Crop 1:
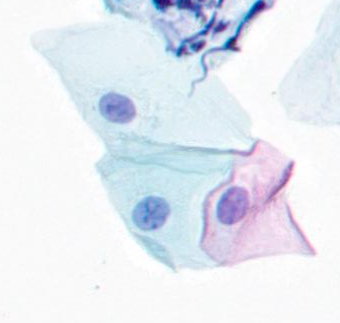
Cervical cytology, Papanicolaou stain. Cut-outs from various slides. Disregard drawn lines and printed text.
The finding here is intermediate squamous cell(s).
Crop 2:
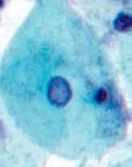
Interpretation: intermediate squamous cell(s).
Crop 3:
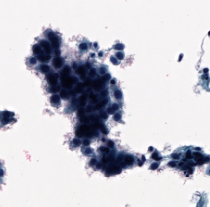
Interpretation: squamous cell carcinoma.
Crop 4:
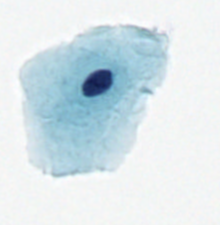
This shows intermediate squamous cell(s).
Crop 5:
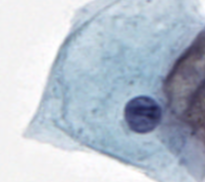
Intermediate squamous cell(s).